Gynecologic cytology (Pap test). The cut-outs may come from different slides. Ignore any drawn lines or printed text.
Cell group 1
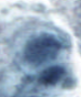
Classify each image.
Trichomonas vaginalis. Category: organism.
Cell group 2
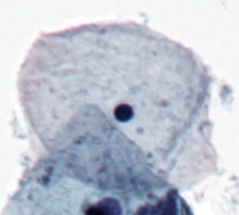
Superficial squamous cell(s).
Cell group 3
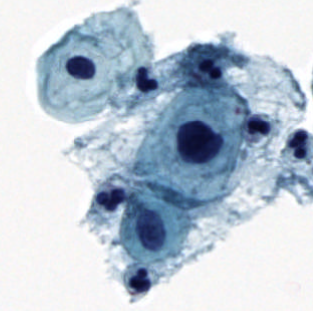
LSIL.
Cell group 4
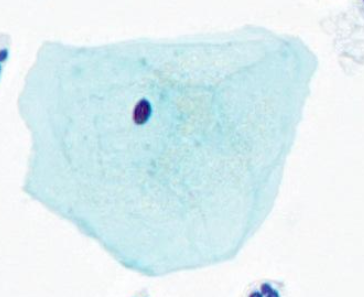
Read as superficial squamous cell(s).
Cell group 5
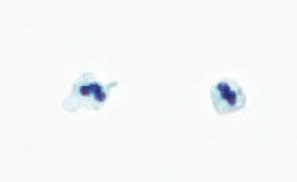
Read as polymorphonuclear neutrophil(s).